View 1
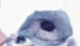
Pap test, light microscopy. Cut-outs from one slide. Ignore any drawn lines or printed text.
Finding: low-grade squamous intraepithelial lesion (LSIL)
Category: epithelial cell abnormality, squamous
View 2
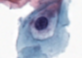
Finding: low-grade squamous intraepithelial lesion (LSIL)
Category: epithelial cell abnormality, squamous
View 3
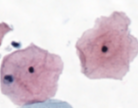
Finding: superficial squamous cell(s)
Category: normal cellular component